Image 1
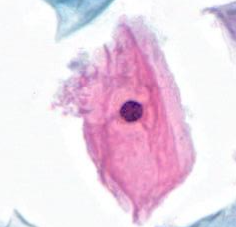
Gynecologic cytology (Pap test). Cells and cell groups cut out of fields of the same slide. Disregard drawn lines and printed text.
Superficial squamous cell(s). Category: normal cellular component.
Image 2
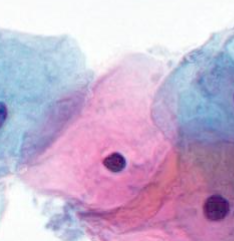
The finding here is superficial squamous cell(s).
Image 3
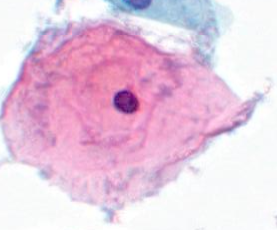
Interpretation: superficial squamous cell(s).
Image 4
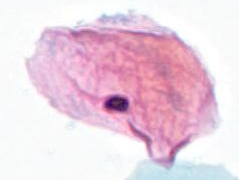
Superficial squamous cell(s). Category: normal cellular component.
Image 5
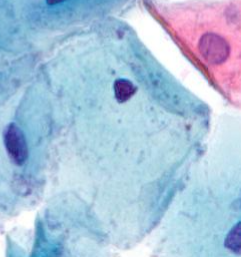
Superficial squamous cell(s).